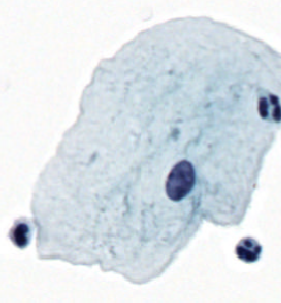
Papanicolaou-stained cervical cytology.
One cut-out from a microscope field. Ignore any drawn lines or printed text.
Intermediate squamous cell(s). Category: normal cellular component.